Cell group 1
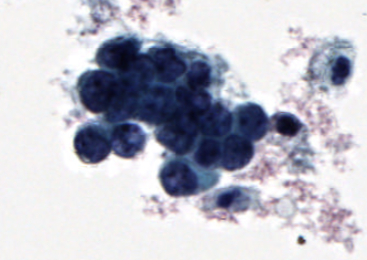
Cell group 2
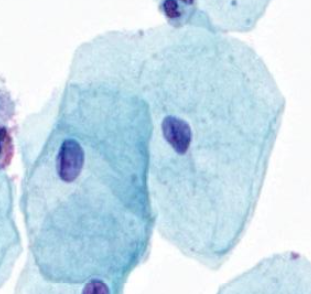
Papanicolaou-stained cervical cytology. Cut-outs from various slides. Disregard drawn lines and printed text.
Cell group 1: endometrial adenocarcinoma
Cell group 2: intermediate squamous cell(s)